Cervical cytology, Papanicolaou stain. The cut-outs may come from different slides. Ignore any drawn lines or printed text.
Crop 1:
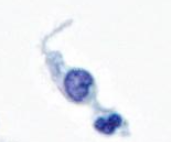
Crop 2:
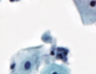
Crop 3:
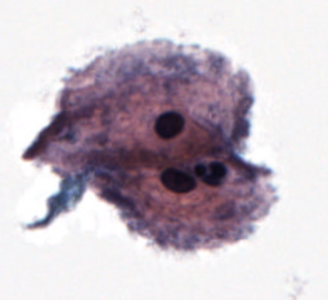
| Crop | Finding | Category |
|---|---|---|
| 1 | histiocyte(s) | - |
| 2 | Trichomonas vaginalis | organism |
| 3 | shift in flora suggestive of bacterial vaginosis | organism |